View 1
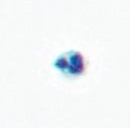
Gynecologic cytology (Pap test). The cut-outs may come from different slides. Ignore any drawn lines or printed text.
Interpretation: polymorphonuclear neutrophil(s).
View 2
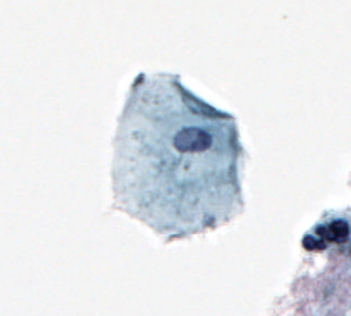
Read as intermediate squamous cell(s).
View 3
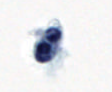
Read as polymorphonuclear neutrophil(s).
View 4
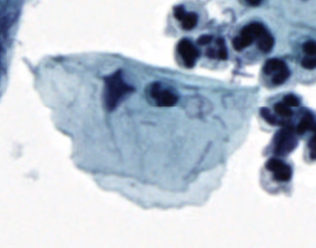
Superficial squamous cell(s). Category: normal cellular component.
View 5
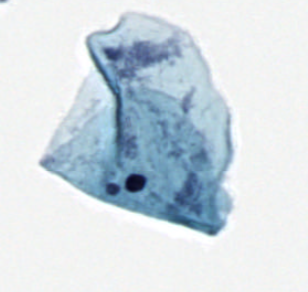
Intermediate squamous cell(s).